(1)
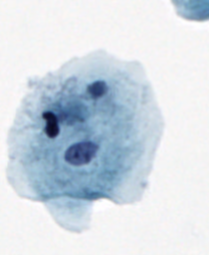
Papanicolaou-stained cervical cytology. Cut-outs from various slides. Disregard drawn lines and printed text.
Intermediate squamous cell(s).
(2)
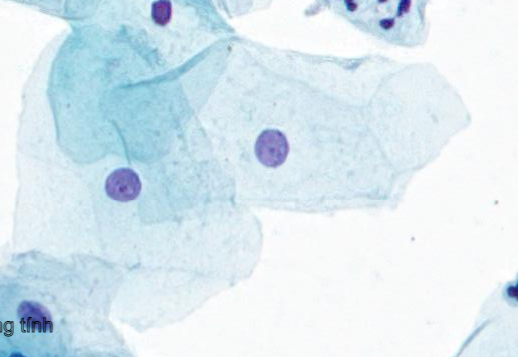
Interpretation: intermediate squamous cell(s).
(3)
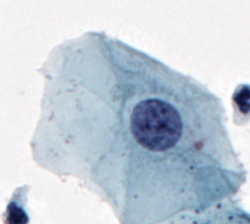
Interpretation: ASC-US.
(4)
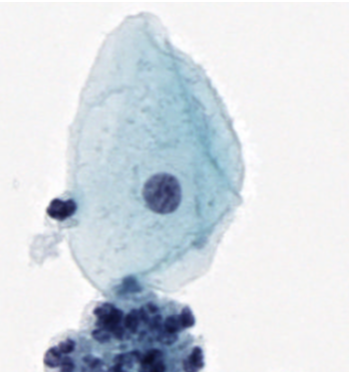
Seen here: intermediate squamous cell(s) (category: normal cellular component).
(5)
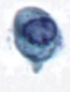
ASC-H. Category: epithelial cell abnormality, squamous.
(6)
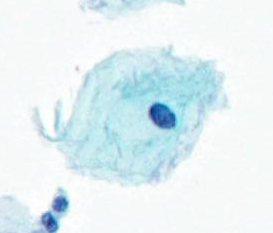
Superficial squamous cell(s). Category: normal cellular component.
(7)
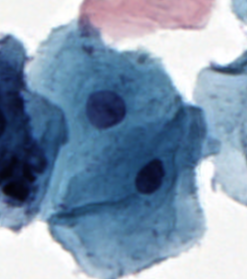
The finding here is intermediate squamous cell(s).
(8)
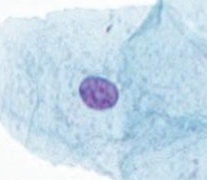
Seen here: intermediate squamous cell(s) (category: normal cellular component).